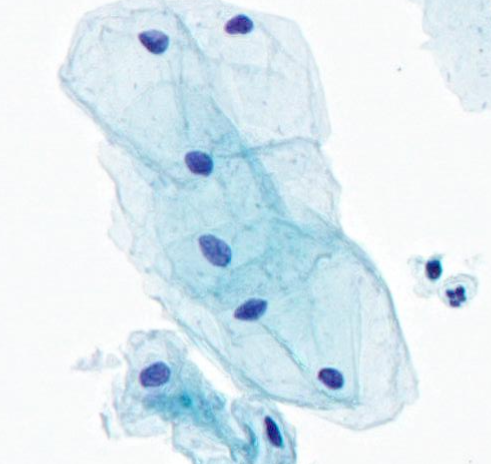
Papanicolaou-stained cervical cytology.
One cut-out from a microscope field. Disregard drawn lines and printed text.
The finding here is intermediate squamous cell(s).